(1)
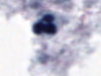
Papanicolaou-stained cervical cytology.
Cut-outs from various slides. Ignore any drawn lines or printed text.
Neutrophil(s).
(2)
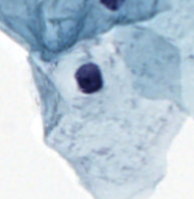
This shows intermediate squamous cell(s).
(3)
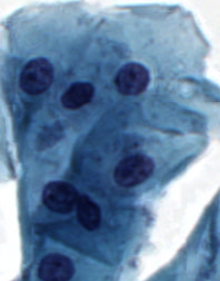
This shows intermediate squamous cell(s).
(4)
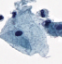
This shows intermediate squamous cell(s).
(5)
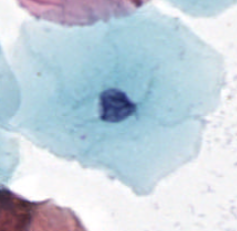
Read as intermediate squamous cell(s).
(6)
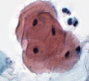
Superficial squamous cell(s). Category: normal cellular component.